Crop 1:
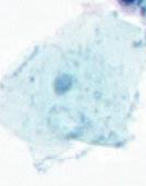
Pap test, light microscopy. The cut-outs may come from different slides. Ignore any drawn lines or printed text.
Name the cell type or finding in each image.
Read as superficial squamous cell(s).
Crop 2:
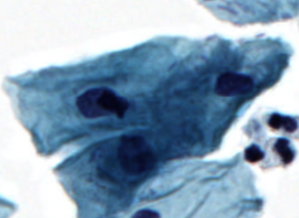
Squamous cell(s) with repair.
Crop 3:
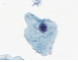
Intermediate squamous cell(s). Category: normal cellular component.
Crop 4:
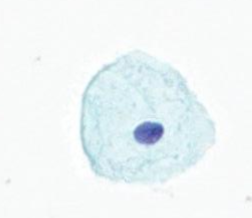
This shows intermediate squamous cell(s).